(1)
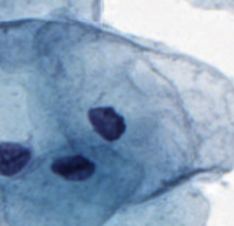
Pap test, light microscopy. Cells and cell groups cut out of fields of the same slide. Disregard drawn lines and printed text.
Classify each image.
Intermediate squamous cell(s).
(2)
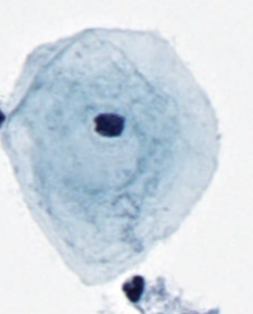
The finding here is superficial squamous cell(s).
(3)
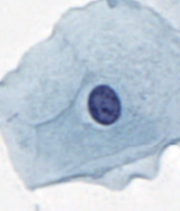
Read as intermediate squamous cell(s).
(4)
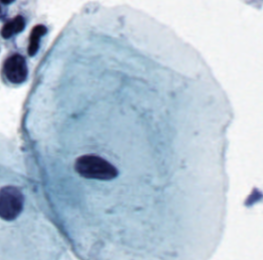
Read as superficial squamous cell(s).
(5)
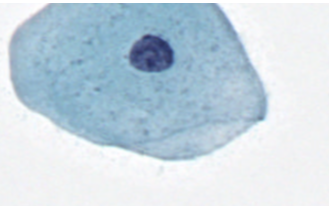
This shows intermediate squamous cell(s).